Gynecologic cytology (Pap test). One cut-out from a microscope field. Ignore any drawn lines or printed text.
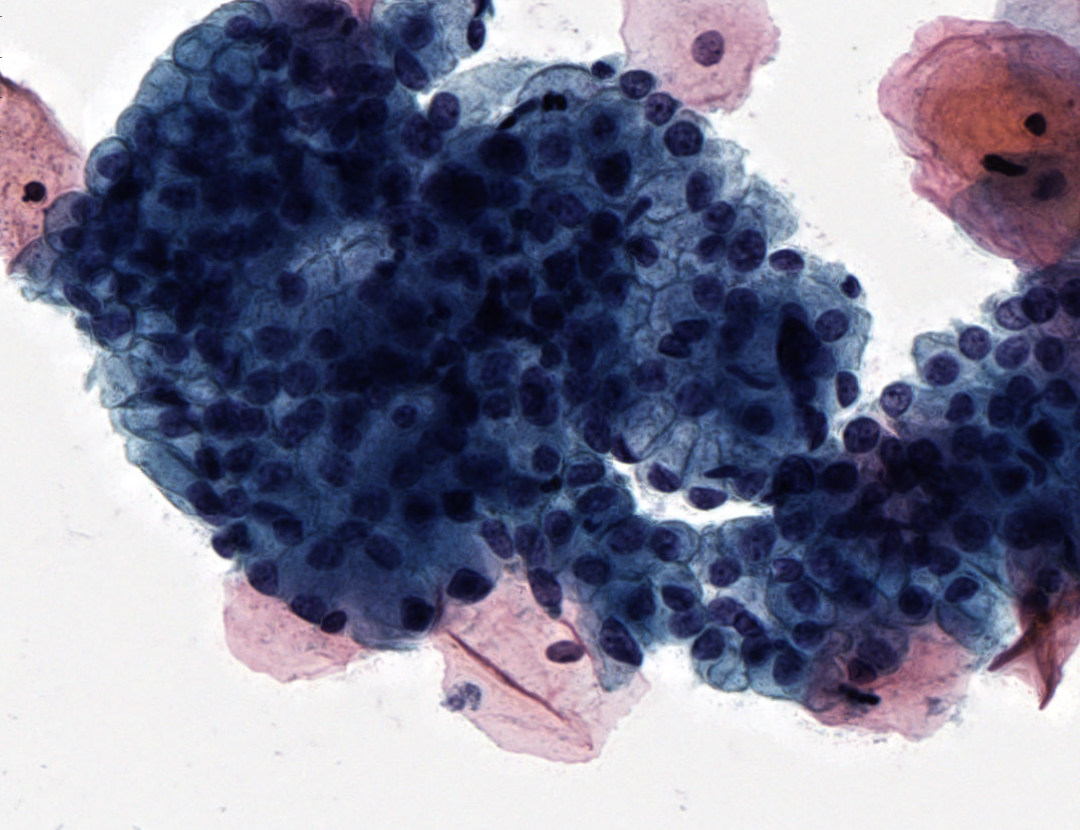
Endocervical cell(s). Category: normal cellular component.